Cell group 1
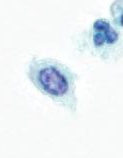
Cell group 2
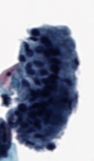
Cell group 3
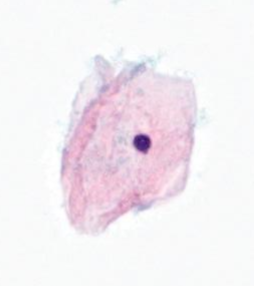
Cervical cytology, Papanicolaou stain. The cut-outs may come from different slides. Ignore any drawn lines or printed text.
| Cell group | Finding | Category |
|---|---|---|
| 1 | histiocyte(s) | - |
| 2 | endocervical glandular cell(s) | normal cellular component |
| 3 | superficial squamous cell(s) | normal cellular component |